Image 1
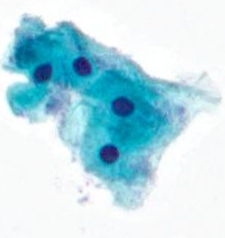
Gynecologic cytology (Pap test).
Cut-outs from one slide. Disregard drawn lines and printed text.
Interpretation: superficial squamous cell(s).
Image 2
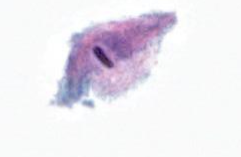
Seen here: superficial squamous cell(s) (category: normal cellular component).
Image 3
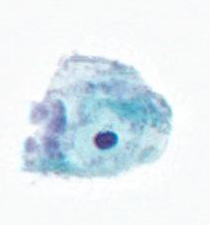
Read as shift in flora suggestive of bacterial vaginosis.
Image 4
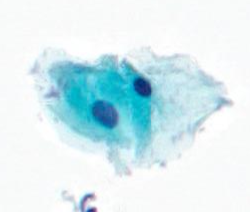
Interpretation: intermediate squamous cell(s).
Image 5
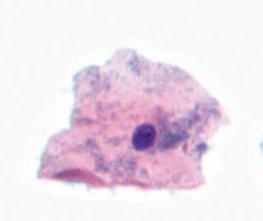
This shows superficial squamous cell(s).
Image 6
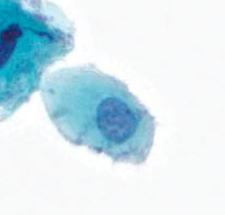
Seen here: squamous metaplasia (category: non-neoplastic finding).